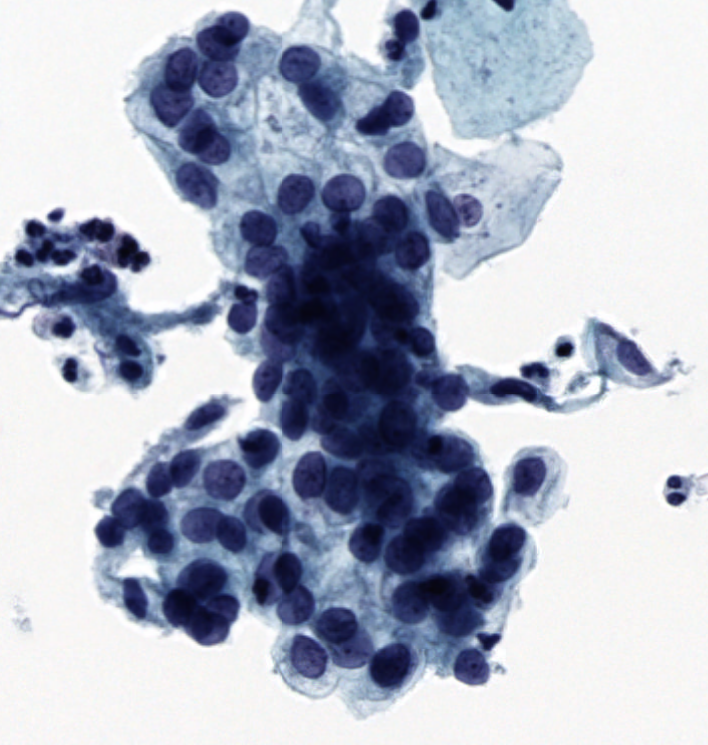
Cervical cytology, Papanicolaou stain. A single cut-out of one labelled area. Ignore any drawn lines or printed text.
Finding: HSIL
Category: epithelial cell abnormality, squamous